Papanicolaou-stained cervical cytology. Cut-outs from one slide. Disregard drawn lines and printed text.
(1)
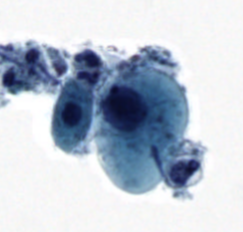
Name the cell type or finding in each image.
Seen here: squamous metaplasia (category: non-neoplastic finding).
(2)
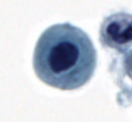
Squamous metaplasia. Category: non-neoplastic finding.
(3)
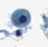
Seen here: squamous metaplasia (category: non-neoplastic finding).
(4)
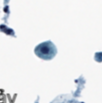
Interpretation: squamous metaplasia.
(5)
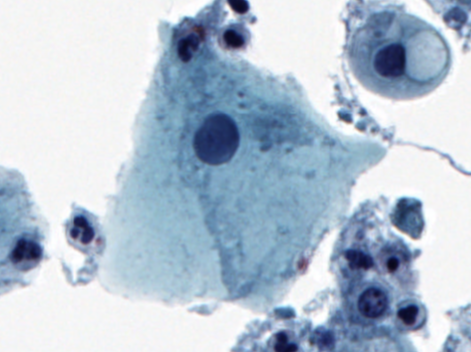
Interpretation: intermediate squamous cell(s).